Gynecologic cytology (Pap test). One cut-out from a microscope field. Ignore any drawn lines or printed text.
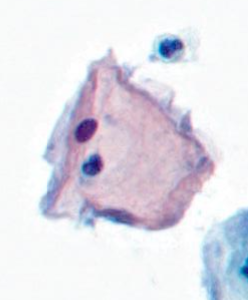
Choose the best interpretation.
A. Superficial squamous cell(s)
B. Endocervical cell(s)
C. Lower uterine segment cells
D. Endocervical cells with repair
A. Superficial squamous cell(s)